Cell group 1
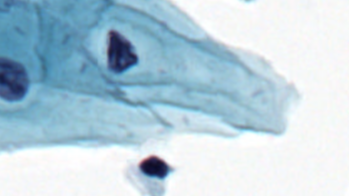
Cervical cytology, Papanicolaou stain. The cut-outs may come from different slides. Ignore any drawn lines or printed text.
Finding: ASC-US
Category: epithelial cell abnormality, squamous
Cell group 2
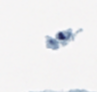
Finding: Trichomonas vaginalis
Category: organism
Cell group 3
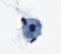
Finding: parabasal cell(s)
Category: normal cellular component
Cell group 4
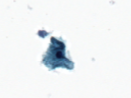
Finding: squamous metaplasia
Category: non-neoplastic finding
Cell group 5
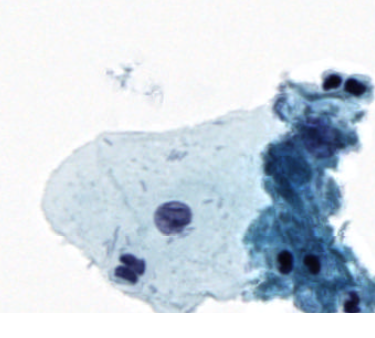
Finding: intermediate squamous cell(s)
Category: normal cellular component